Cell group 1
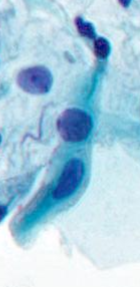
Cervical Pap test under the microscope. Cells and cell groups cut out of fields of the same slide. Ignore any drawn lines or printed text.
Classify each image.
The finding here is squamous metaplasia.
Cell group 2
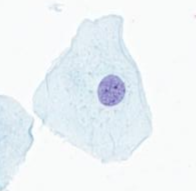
Intermediate squamous cell(s). Category: normal cellular component.
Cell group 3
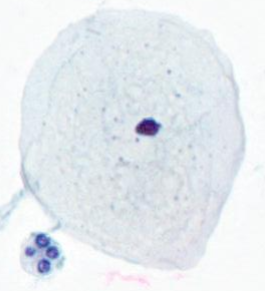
Superficial squamous cell(s).
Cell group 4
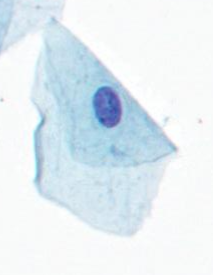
Intermediate squamous cell(s).
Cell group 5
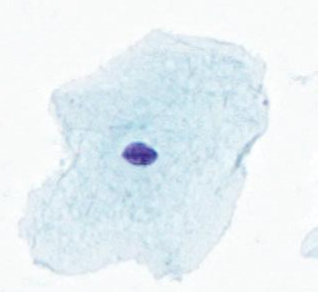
The finding here is intermediate squamous cell(s).
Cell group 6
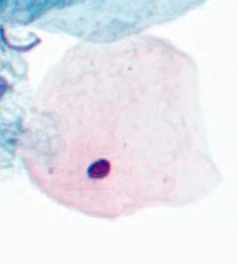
Interpretation: superficial squamous cell(s).